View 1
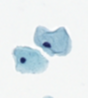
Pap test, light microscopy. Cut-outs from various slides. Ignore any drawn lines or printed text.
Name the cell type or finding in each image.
Read as superficial squamous cell(s).
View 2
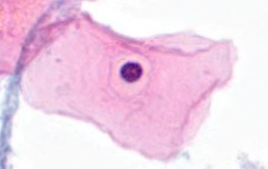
Superficial squamous cell(s).
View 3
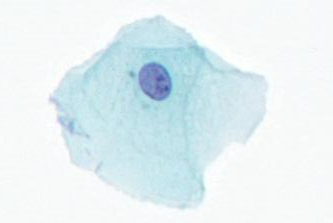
Interpretation: intermediate squamous cell(s).
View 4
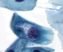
LSIL. Category: epithelial cell abnormality, squamous.
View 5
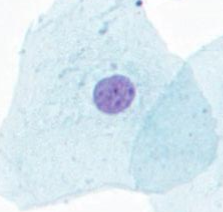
Intermediate squamous cell(s). Category: normal cellular component.